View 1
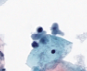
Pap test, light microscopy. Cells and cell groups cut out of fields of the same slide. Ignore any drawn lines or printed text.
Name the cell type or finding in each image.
This shows Trichomonas vaginalis.
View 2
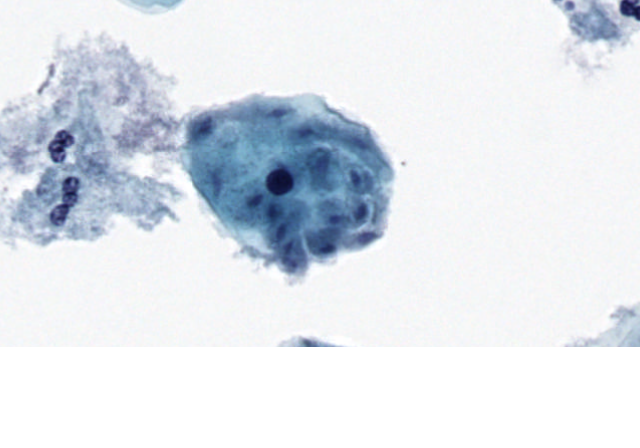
Read as Trichomonas vaginalis.
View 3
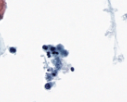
Read as Trichomonas vaginalis.
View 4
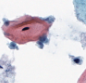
Trichomonas vaginalis.
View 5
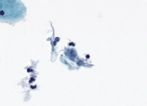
Trichomonas vaginalis.